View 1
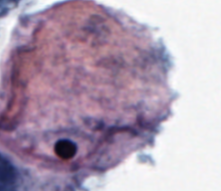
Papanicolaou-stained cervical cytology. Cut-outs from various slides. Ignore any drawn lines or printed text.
Finding: superficial squamous cell(s)
Category: normal cellular component
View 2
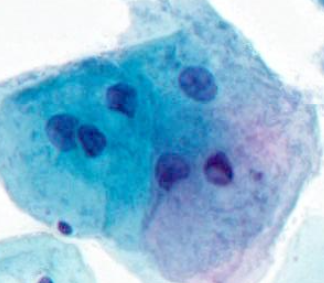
Finding: Gardnerella vaginalis
Category: organism
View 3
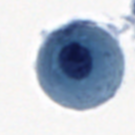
Finding: parabasal cell(s)
Category: normal cellular component